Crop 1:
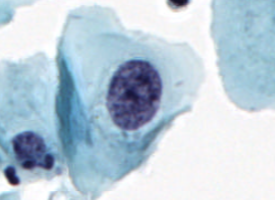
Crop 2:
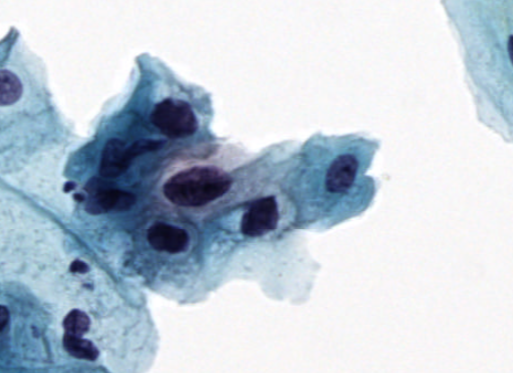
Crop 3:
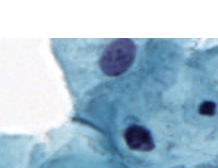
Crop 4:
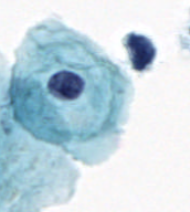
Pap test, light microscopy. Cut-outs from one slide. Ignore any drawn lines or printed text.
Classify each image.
Crop 1: low-grade squamous intraepithelial lesion (LSIL)
Crop 2: ASC-H
Crop 3: intermediate squamous cell(s)
Crop 4: intermediate squamous cell(s)